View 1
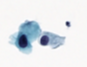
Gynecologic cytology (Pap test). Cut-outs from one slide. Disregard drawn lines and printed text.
{"finding": "ASC-H", "category": "epithelial cell abnormality, squamous"}
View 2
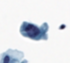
{"finding": "ASC-H", "category": "epithelial cell abnormality, squamous"}
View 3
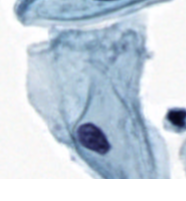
{"finding": "intermediate squamous cell(s)", "category": "normal cellular component"}
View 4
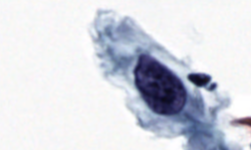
{"finding": "ASC-H", "category": "epithelial cell abnormality, squamous"}
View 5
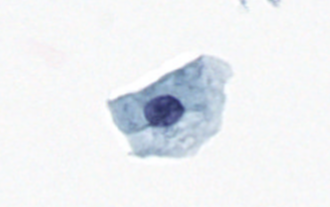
{"finding": "intermediate squamous cell(s)", "category": "normal cellular component"}